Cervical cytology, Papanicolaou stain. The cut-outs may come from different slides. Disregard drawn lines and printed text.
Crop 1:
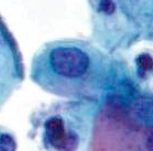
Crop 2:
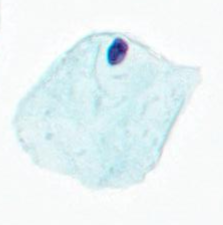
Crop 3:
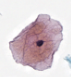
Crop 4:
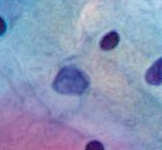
Crop 1: atypical squamous cells, cannot exclude HSIL (ASC-H)
Crop 2: superficial squamous cell(s)
Crop 3: superficial squamous cell(s)
Crop 4: intermediate squamous cell(s)